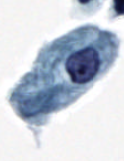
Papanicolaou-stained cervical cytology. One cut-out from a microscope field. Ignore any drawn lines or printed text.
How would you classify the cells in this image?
Seen here: squamous metaplasia (category: non-neoplastic finding).